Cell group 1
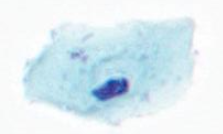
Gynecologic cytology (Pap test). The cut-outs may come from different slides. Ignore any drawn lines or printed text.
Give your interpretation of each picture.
Superficial squamous cell(s). Category: normal cellular component.
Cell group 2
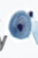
Read as atypical squamous cells of undetermined significance (ASC-US).
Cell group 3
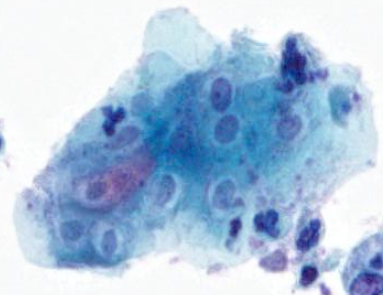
Trichomonas vaginalis.
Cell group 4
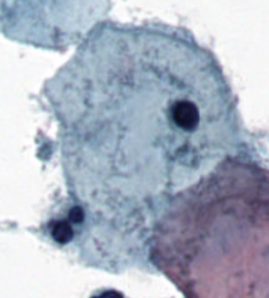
Superficial squamous cell(s). Category: normal cellular component.
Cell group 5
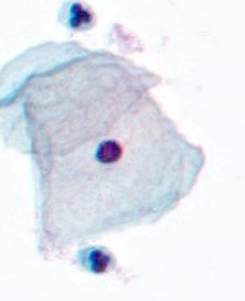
Interpretation: superficial squamous cell(s).
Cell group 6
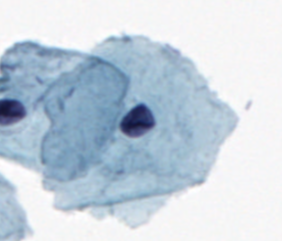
Read as intermediate squamous cell(s).